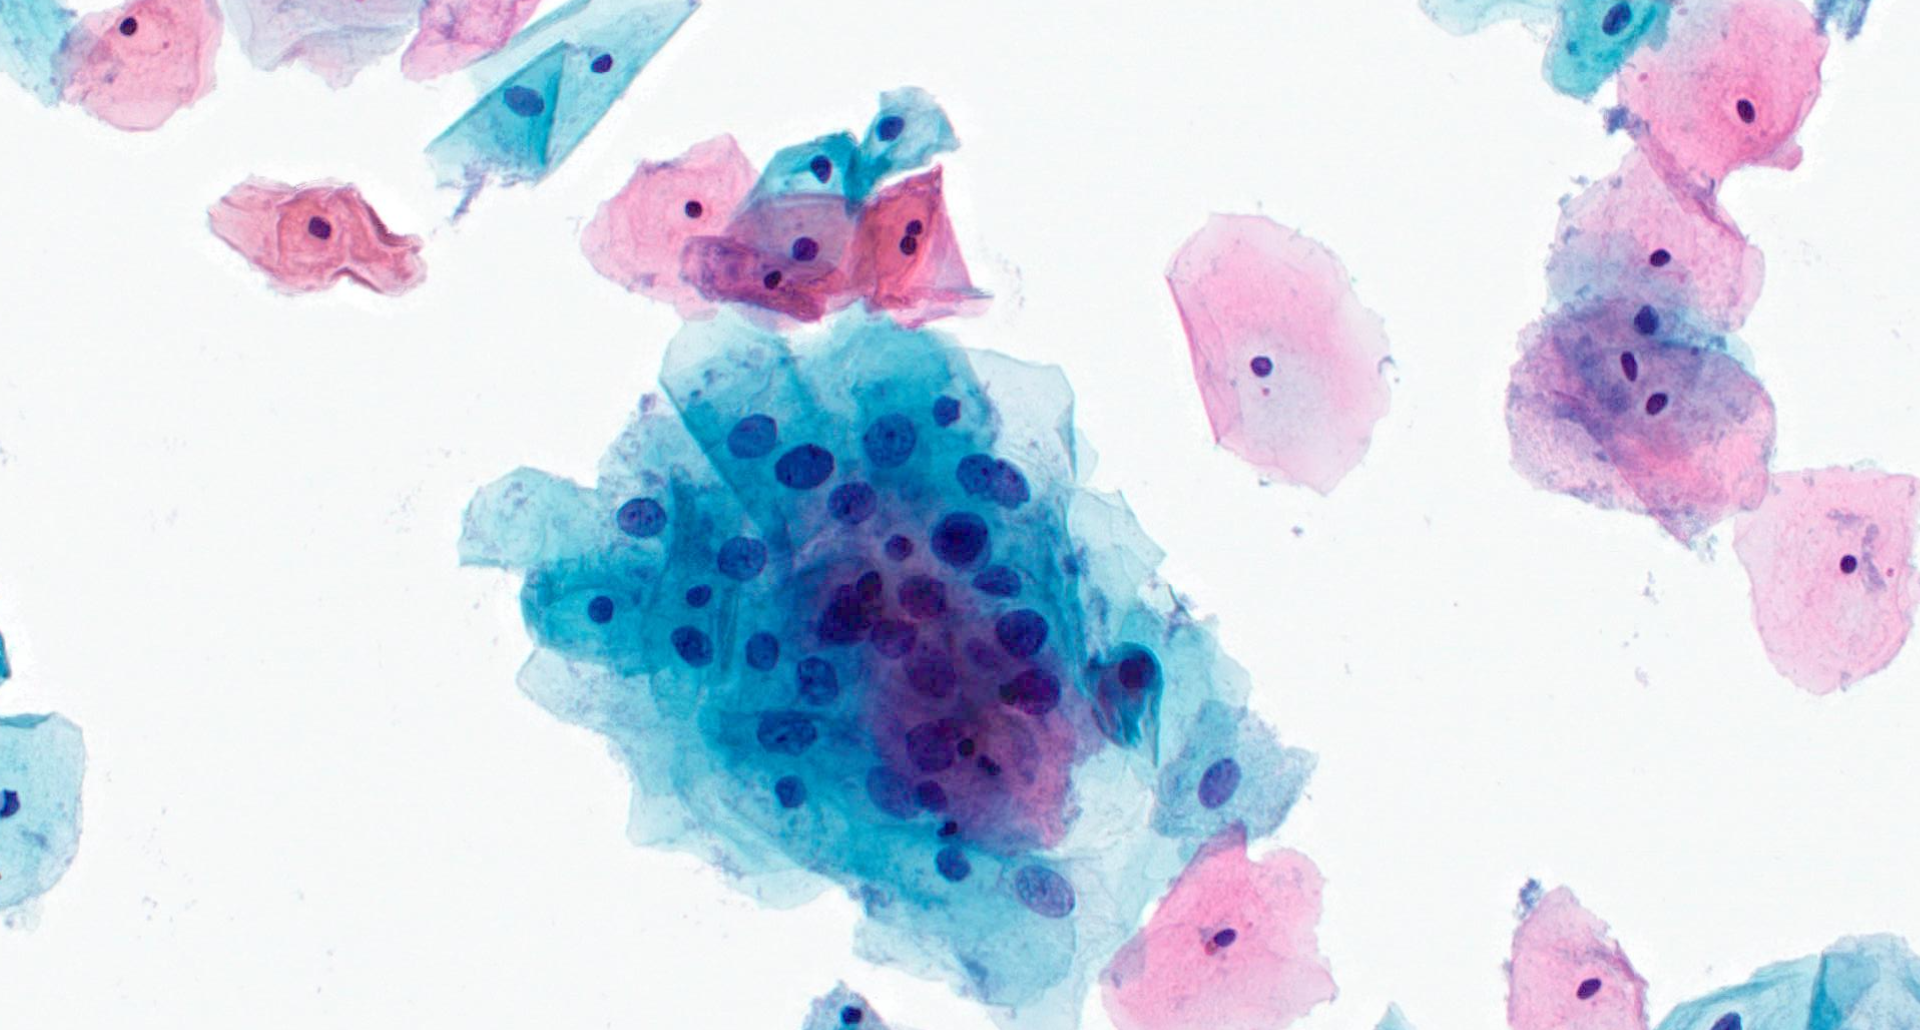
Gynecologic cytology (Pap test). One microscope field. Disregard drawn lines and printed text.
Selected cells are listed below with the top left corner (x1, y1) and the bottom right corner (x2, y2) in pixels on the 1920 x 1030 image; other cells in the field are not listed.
1. Superficial squamous cell(s): x1=183, y1=160, x2=435, y2=309
2. Superficial squamous cell(s): x1=1500, y1=119, x2=1789, y2=536